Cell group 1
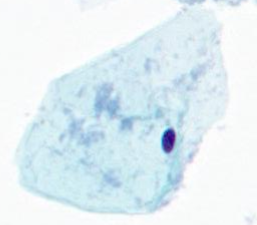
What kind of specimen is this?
Cervical cytology, Papanicolaou stain.
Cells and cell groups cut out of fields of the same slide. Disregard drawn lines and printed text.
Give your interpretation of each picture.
Superficial squamous cell(s).
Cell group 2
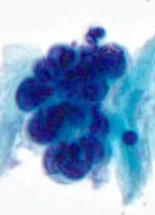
Interpretation: HSIL.
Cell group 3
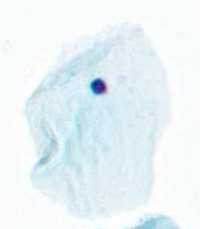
Superficial squamous cell(s).
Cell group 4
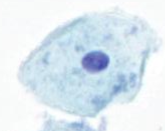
Read as intermediate squamous cell(s).
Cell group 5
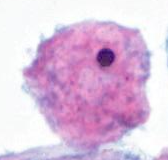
Read as superficial squamous cell(s).
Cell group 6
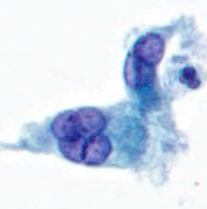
The finding here is atypical endocervical cells, not otherwise specified.
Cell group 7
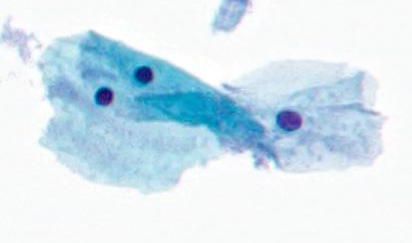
This shows Gardnerella vaginalis (shift in flora suggestive of bacterial vaginosis).
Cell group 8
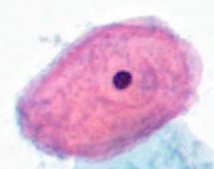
This shows superficial squamous cell(s).